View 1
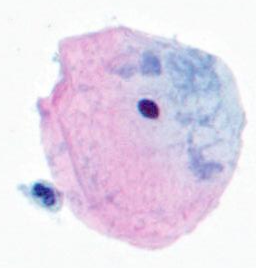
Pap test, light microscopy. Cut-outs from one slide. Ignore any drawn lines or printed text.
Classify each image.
Read as superficial squamous cell(s).
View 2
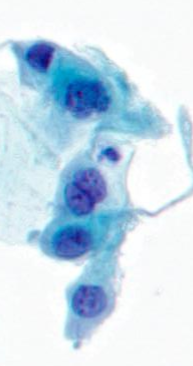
Interpretation: atypical squamous cells, cannot exclude HSIL (ASC-H).
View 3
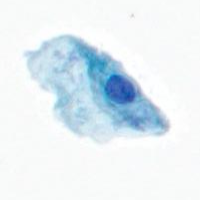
Intermediate squamous cell(s). Category: normal cellular component.
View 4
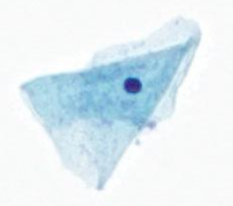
Intermediate squamous cell(s).
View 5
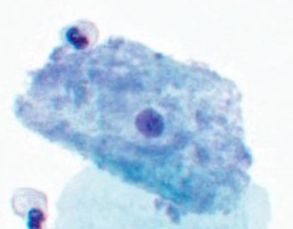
The finding here is Gardnerella vaginalis.